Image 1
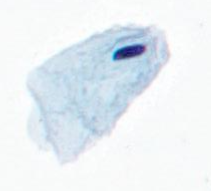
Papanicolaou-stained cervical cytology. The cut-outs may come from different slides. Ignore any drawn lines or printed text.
Superficial squamous cell(s). Category: normal cellular component.
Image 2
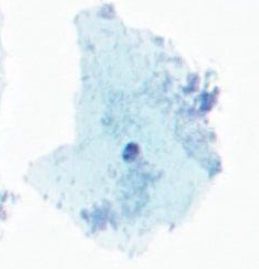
This shows Gardnerella vaginalis (shift in flora suggestive of bacterial vaginosis).
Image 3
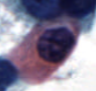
Interpretation: ASC-H.
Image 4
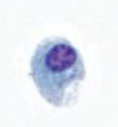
Interpretation: histiocyte(s).
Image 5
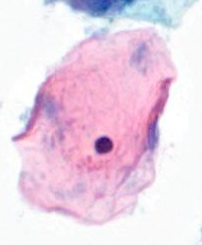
Interpretation: superficial squamous cell(s).